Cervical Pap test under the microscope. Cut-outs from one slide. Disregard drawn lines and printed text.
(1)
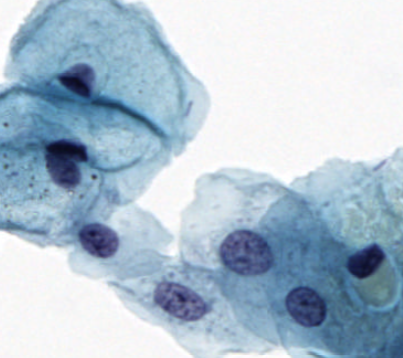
This shows ASC-US.
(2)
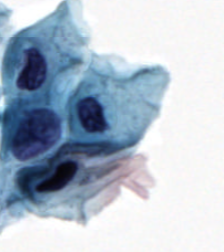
Interpretation: LSIL.
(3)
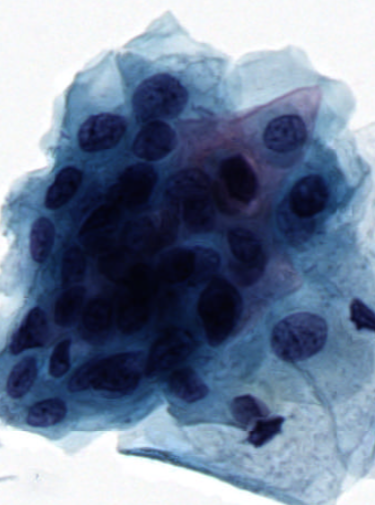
LSIL.